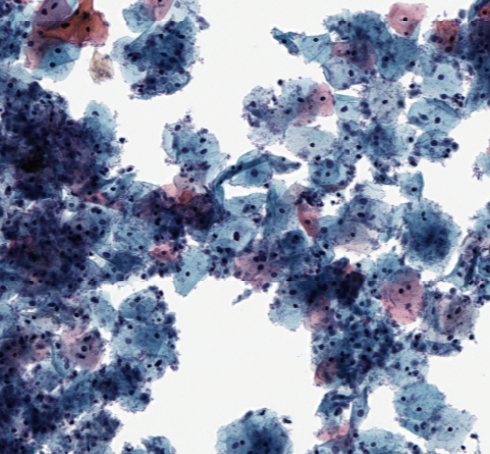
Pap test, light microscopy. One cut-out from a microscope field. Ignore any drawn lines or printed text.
Finding: Gardnerella vaginalis
Category: organism